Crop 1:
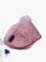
Cervical cytology, Papanicolaou stain.
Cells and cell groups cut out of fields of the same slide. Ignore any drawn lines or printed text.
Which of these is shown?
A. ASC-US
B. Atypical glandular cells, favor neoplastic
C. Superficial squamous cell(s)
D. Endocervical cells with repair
C. Superficial squamous cell(s)
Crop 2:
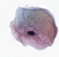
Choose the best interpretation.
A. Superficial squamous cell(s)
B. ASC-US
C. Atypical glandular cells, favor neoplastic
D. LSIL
A. Superficial squamous cell(s)
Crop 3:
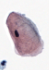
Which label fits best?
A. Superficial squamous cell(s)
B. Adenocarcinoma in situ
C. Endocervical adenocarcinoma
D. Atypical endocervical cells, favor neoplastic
A. Superficial squamous cell(s)